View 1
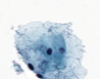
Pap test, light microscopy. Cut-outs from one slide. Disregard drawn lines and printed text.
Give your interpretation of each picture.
Gardnerella vaginalis.
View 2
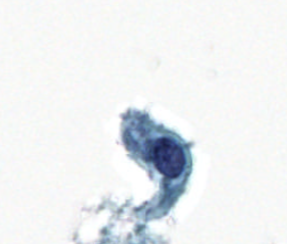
This shows intermediate squamous cell(s).
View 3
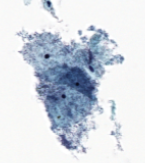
Seen here: Gardnerella vaginalis (category: organism).